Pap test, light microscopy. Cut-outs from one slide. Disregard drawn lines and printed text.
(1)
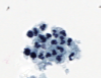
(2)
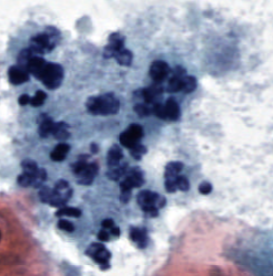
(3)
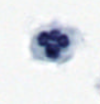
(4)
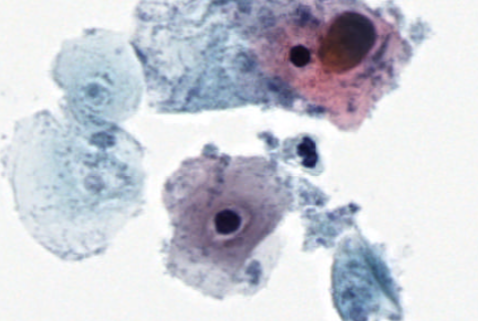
{"image_1": "neutrophil(s)", "image_2": "neutrophil(s)", "image_3": "neutrophil(s)", "image_4": "Gardnerella vaginalis"}